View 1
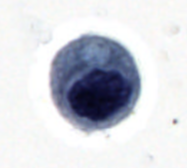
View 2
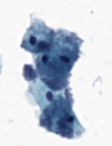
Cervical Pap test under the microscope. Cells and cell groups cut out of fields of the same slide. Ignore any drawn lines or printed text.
View 1: atypical squamous cells, cannot exclude HSIL (ASC-H)
View 2: shift in flora suggestive of bacterial vaginosis